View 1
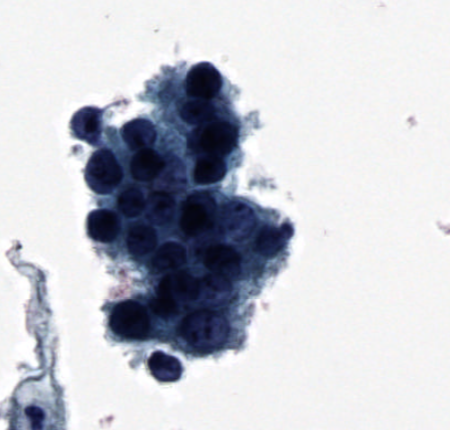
Cervical cytology, Papanicolaou stain.
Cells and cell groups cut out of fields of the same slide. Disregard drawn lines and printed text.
Adenocarcinoma, NOS.
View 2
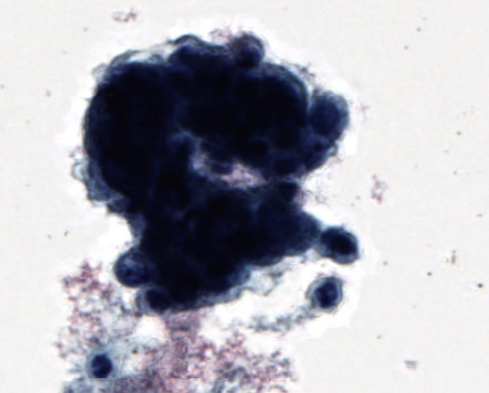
Read as endometrial adenocarcinoma.
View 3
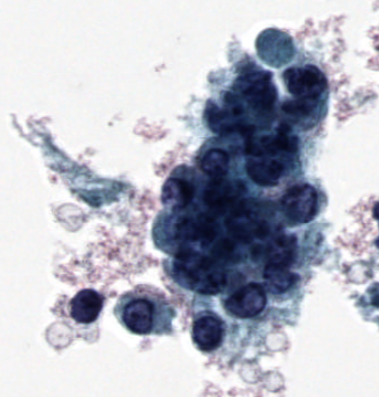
Seen here: adenocarcinoma, NOS (category: epithelial cell abnormality, glandular).
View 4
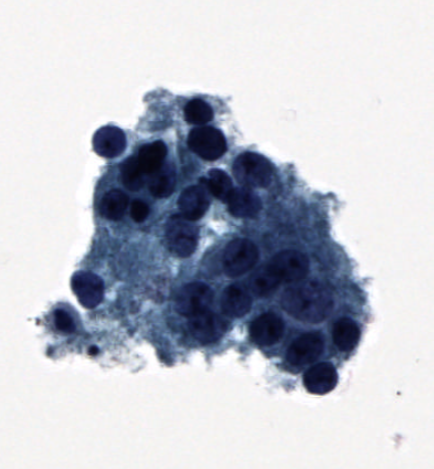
Seen here: adenocarcinoma, NOS (category: epithelial cell abnormality, glandular).
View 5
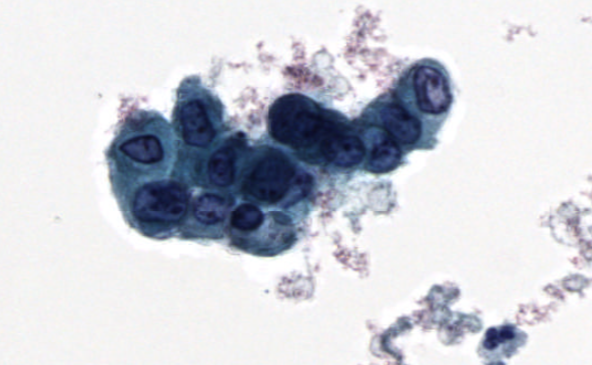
Seen here: adenocarcinoma, NOS (category: epithelial cell abnormality, glandular).
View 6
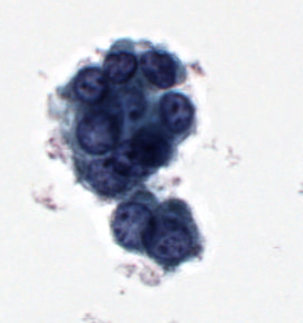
This shows adenocarcinoma, NOS.